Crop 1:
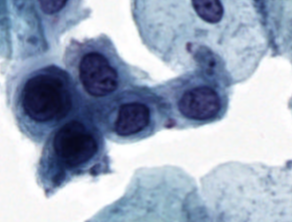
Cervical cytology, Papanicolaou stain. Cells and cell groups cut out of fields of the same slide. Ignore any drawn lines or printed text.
{"finding": "squamous metaplasia", "category": "non-neoplastic finding"}
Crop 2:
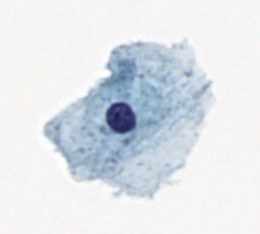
{"finding": "intermediate squamous cell(s)", "category": "normal cellular component"}
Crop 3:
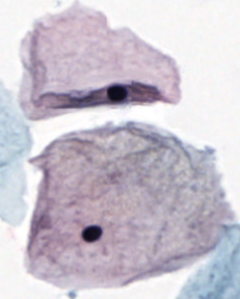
{"finding": "superficial squamous cell(s)", "category": "normal cellular component"}
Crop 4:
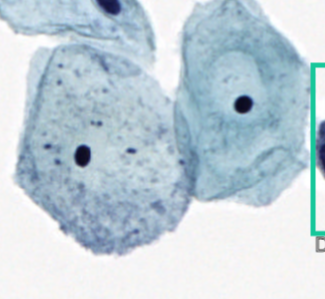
{"finding": "superficial squamous cell(s)", "category": "normal cellular component"}
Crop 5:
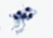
{"finding": "neutrophil(s)"}
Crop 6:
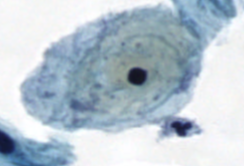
{"finding": "superficial squamous cell(s)", "category": "normal cellular component"}
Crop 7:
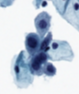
{"finding": "squamous metaplasia", "category": "non-neoplastic finding"}
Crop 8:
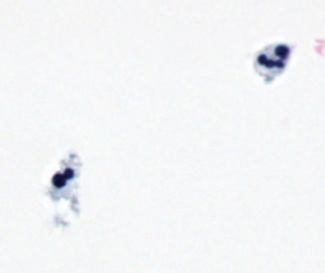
{"finding": "neutrophil(s)"}